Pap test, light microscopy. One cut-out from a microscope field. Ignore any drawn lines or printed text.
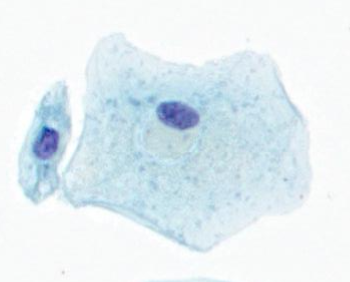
Intermediate squamous cell(s). Category: normal cellular component.